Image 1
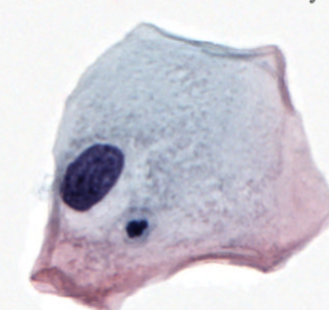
Cervical Pap test under the microscope.
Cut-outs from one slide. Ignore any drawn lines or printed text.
Interpretation: ASC-US.
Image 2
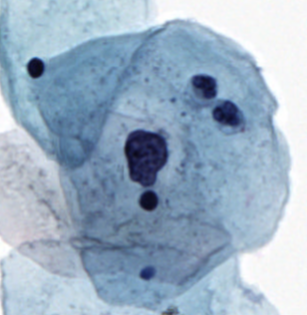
Low-grade squamous intraepithelial lesion (LSIL). Category: epithelial cell abnormality, squamous.